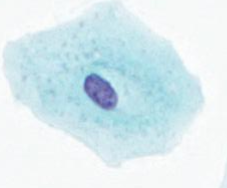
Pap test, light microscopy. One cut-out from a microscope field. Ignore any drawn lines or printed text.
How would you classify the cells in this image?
Intermediate squamous cell(s).